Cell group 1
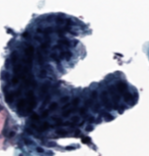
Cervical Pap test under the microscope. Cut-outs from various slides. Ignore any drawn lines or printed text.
Read as endocervical cell(s).
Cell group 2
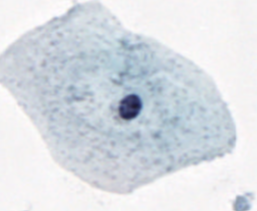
Seen here: superficial squamous cell(s) (category: normal cellular component).
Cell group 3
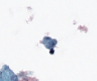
Seen here: Trichomonas vaginalis (category: organism).
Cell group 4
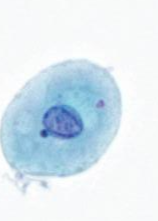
Parabasal cell(s).
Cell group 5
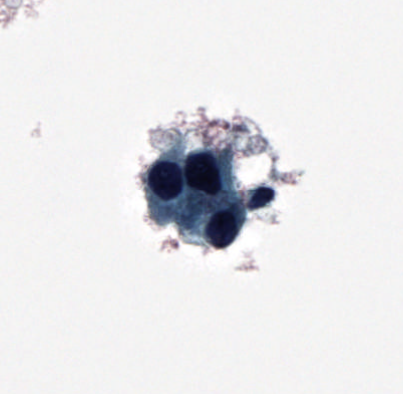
The finding here is atypical endocervical cells, favor neoplastic.
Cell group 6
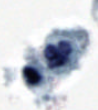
Neutrophil(s).
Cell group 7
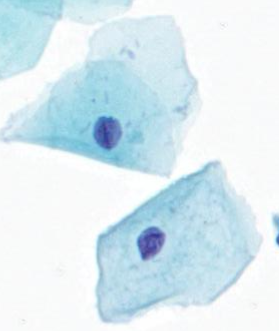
This shows intermediate squamous cell(s).
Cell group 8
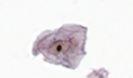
Seen here: superficial squamous cell(s) (category: normal cellular component).